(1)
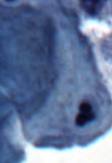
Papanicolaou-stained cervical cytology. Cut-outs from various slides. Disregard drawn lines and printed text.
Finding: superficial squamous cell(s)
Category: normal cellular component
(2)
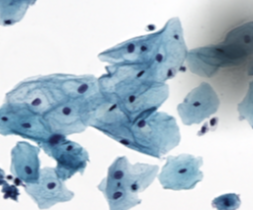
Finding: intermediate squamous cell(s)
Category: normal cellular component
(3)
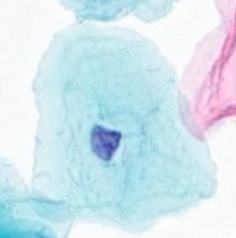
Finding: intermediate squamous cell(s)
Category: normal cellular component
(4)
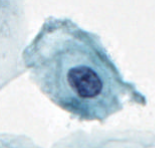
Finding: intermediate squamous cell(s)
Category: normal cellular component
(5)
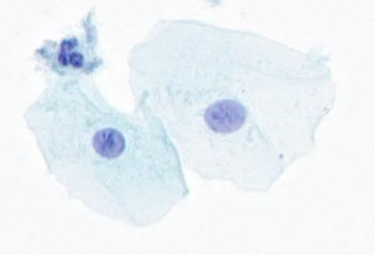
Finding: intermediate squamous cell(s)
Category: normal cellular component
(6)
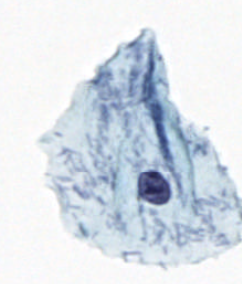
Finding: intermediate squamous cell(s)
Category: normal cellular component